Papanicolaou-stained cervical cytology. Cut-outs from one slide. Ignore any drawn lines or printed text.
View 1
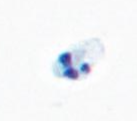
The finding here is neutrophil(s).
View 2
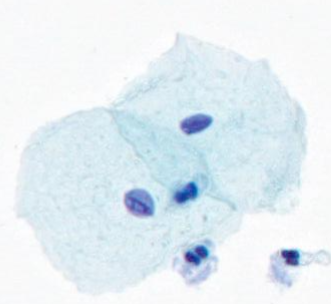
Intermediate squamous cell(s).
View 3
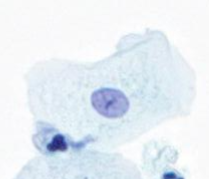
Seen here: intermediate squamous cell(s) (category: normal cellular component).
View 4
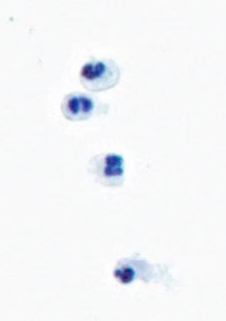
Read as neutrophil(s).
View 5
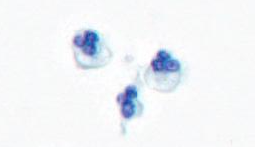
Neutrophil(s).